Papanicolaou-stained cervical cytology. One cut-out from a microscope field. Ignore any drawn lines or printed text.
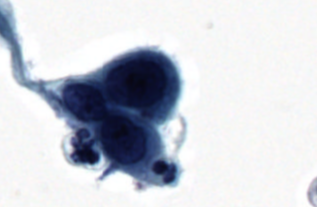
Interpretation: atypical glandular cells, favor neoplastic.